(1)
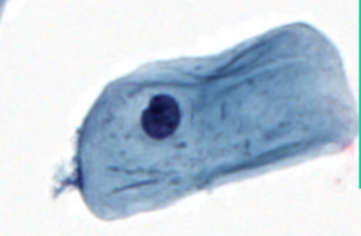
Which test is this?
Cervical cytology, Papanicolaou stain.
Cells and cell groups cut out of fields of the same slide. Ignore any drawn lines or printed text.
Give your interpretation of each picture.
Interpretation: intermediate squamous cell(s).
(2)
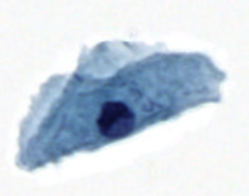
Intermediate squamous cell(s). Category: normal cellular component.
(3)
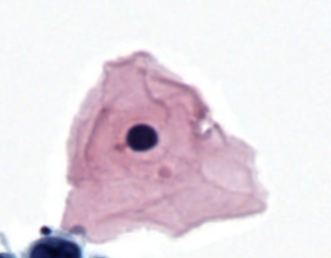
Read as superficial squamous cell(s).
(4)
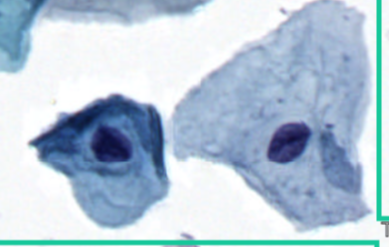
Interpretation: intermediate squamous cell(s).
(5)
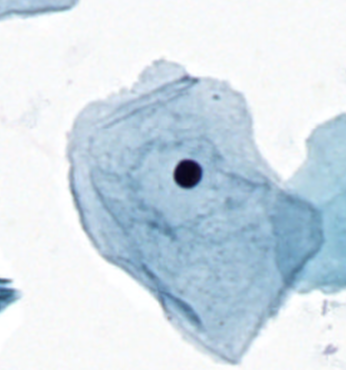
Superficial squamous cell(s). Category: normal cellular component.
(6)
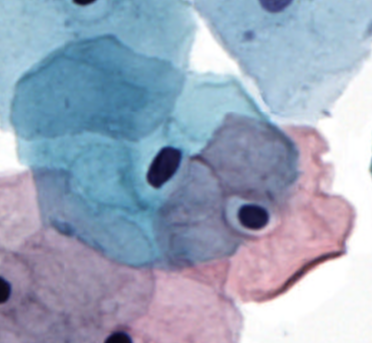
This shows superficial squamous cell(s).